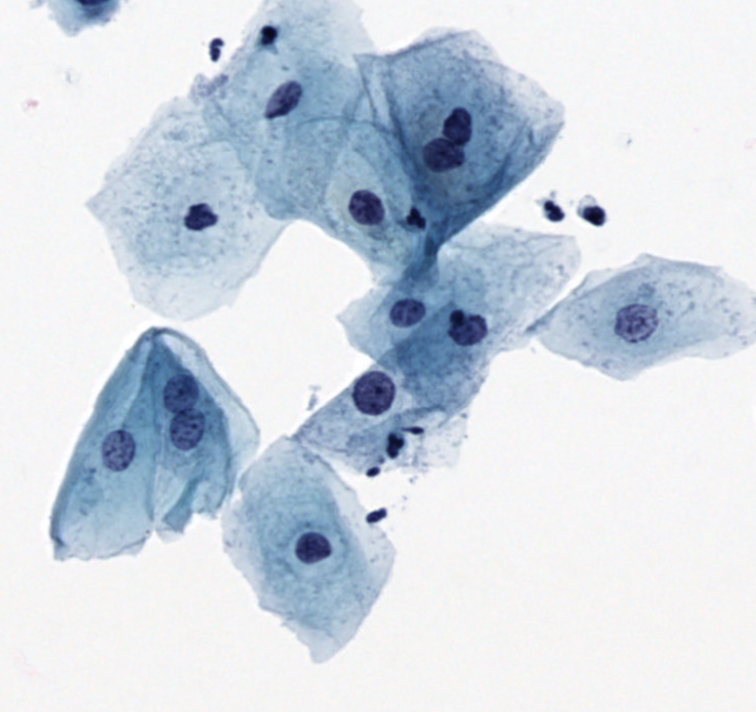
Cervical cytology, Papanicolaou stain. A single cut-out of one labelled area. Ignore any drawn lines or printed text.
Finding: intermediate squamous cell(s)
Category: normal cellular component